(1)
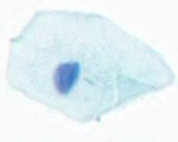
Cervical cytology, Papanicolaou stain.
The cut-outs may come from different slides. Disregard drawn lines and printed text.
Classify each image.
Intermediate squamous cell(s).
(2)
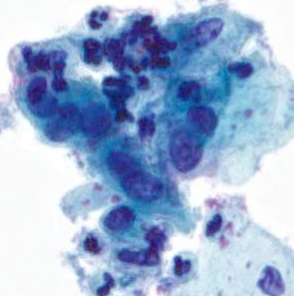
High-grade squamous intraepithelial lesion (HSIL). Category: epithelial cell abnormality, squamous.
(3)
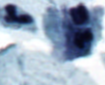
Interpretation: neutrophil(s).
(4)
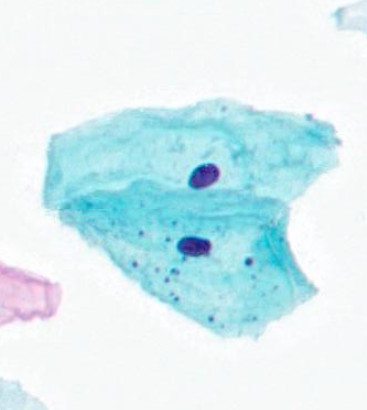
Read as superficial squamous cell(s).